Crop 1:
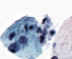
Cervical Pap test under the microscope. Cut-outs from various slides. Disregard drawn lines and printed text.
Polymorphonuclear neutrophil(s).
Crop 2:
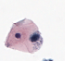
Seen here: superficial squamous cell(s) (category: normal cellular component).